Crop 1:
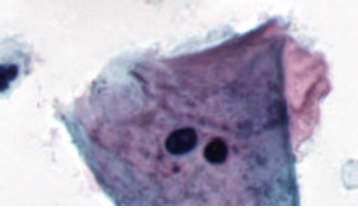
Cervical cytology, Papanicolaou stain.
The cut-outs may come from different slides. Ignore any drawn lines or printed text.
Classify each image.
Superficial squamous cell(s). Category: normal cellular component.
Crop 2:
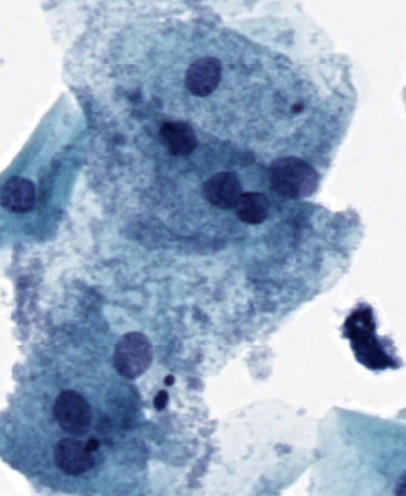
Interpretation: Gardnerella vaginalis (shift in flora suggestive of bacterial vaginosis).
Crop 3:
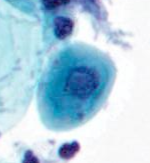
Seen here: squamous metaplasia (category: non-neoplastic finding).
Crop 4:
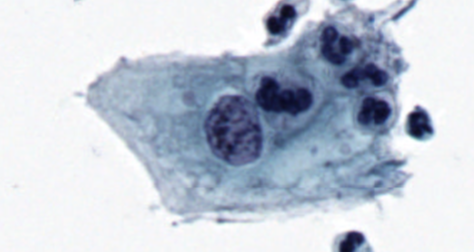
Interpretation: ASC-US.